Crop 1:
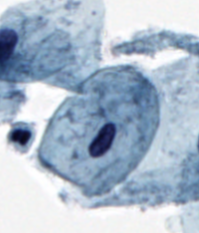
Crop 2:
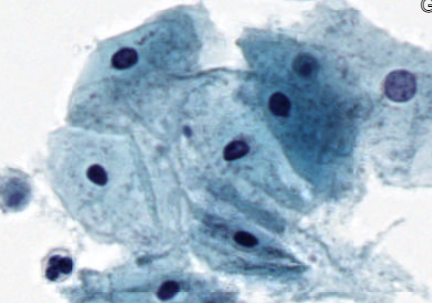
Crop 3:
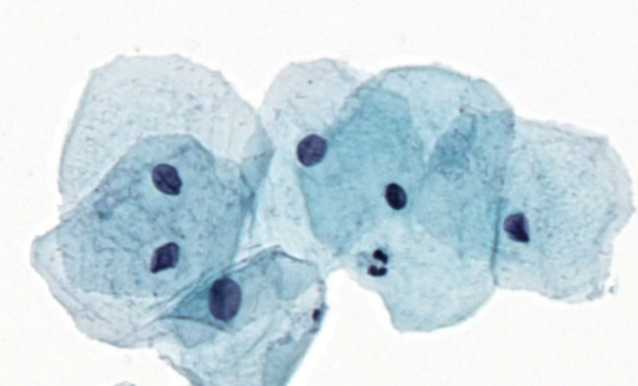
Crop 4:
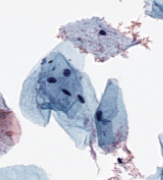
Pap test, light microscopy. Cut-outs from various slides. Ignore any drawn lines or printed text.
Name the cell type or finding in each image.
Crop 1: superficial squamous cell(s)
Crop 2: Gardnerella vaginalis
Crop 3: intermediate squamous cell(s)
Crop 4: intermediate squamous cell(s)